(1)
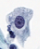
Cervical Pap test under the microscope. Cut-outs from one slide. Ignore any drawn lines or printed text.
Low-grade squamous intraepithelial lesion (LSIL). Category: epithelial cell abnormality, squamous.
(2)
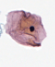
Superficial squamous cell(s). Category: normal cellular component.
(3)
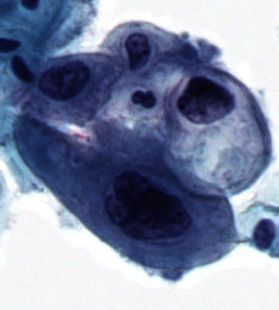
The finding here is HSIL.
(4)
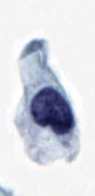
This shows low-grade squamous intraepithelial lesion (LSIL).
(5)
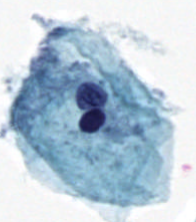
Seen here: intermediate squamous cell(s) (category: normal cellular component).
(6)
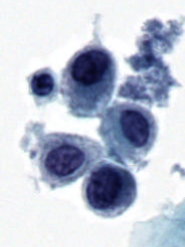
HSIL. Category: epithelial cell abnormality, squamous.